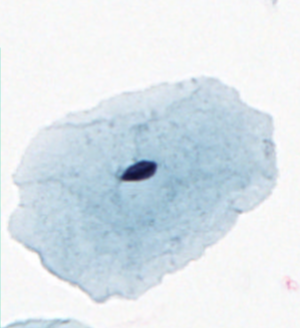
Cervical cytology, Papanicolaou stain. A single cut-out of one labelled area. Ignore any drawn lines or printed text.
The finding here is intermediate squamous cell(s).